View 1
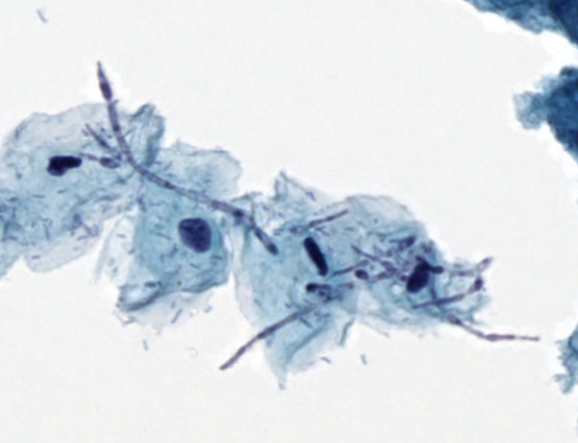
Papanicolaou-stained cervical cytology.
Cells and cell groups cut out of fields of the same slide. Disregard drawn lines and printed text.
Finding: fungal organisms morphologically consistent with Candida spp.
Category: organism
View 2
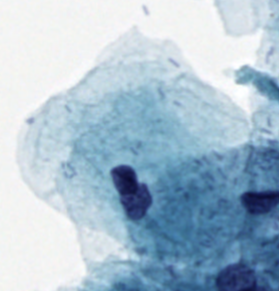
Finding: intermediate squamous cell(s)
Category: normal cellular component
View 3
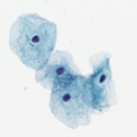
Finding: superficial squamous cell(s)
Category: normal cellular component
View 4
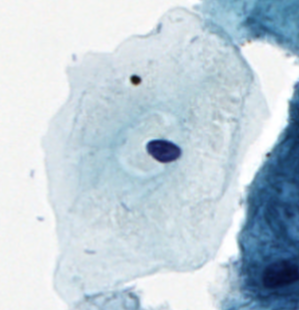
Finding: intermediate squamous cell(s)
Category: normal cellular component
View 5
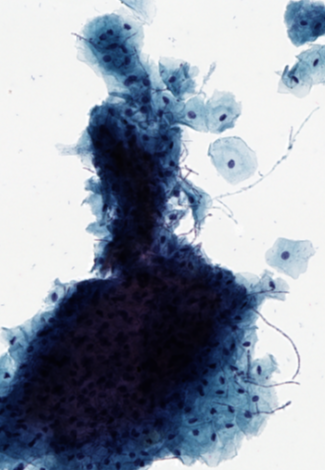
Finding: fungal organisms morphologically consistent with Candida spp.
Category: organism
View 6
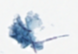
Finding: fungal organisms morphologically consistent with Candida spp.
Category: organism
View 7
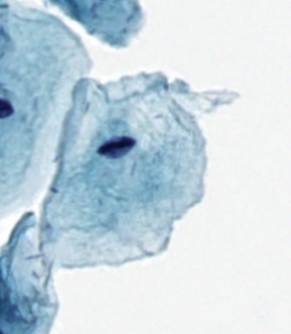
Finding: superficial squamous cell(s)
Category: normal cellular component
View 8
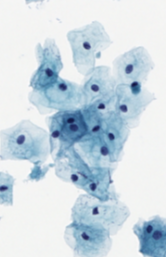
Finding: intermediate squamous cell(s)
Category: normal cellular component